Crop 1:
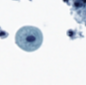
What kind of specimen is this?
Papanicolaou-stained cervical cytology.
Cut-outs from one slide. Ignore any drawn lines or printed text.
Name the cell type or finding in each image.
This shows squamous metaplasia.
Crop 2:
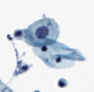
Interpretation: atypical squamous cells of undetermined significance (ASC-US).
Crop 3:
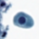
Squamous metaplasia. Category: non-neoplastic finding.
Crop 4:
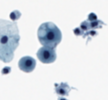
Squamous metaplasia. Category: non-neoplastic finding.
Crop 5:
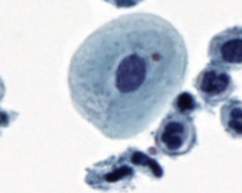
The finding here is intermediate squamous cell(s).
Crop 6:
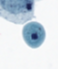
Interpretation: squamous metaplasia.